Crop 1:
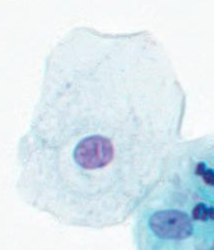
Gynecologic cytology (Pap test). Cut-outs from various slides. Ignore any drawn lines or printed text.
This shows intermediate squamous cell(s).
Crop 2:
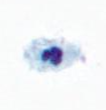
This shows neutrophil(s).
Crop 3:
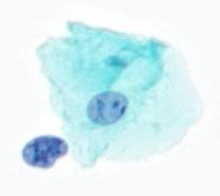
Read as intermediate squamous cell(s).
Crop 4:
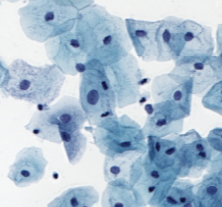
Intermediate squamous cell(s).